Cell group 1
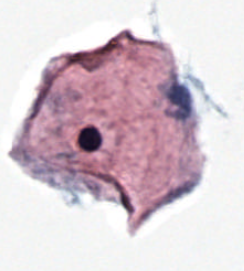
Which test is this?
Cervical Pap test under the microscope.
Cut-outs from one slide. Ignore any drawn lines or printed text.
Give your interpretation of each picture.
Seen here: superficial squamous cell(s) (category: normal cellular component).
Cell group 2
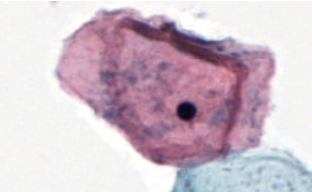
This shows superficial squamous cell(s).
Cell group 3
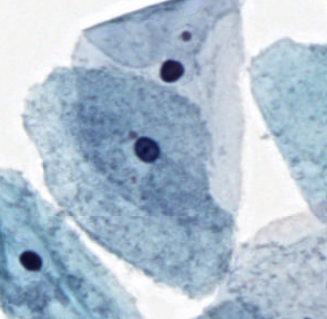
Gardnerella vaginalis.
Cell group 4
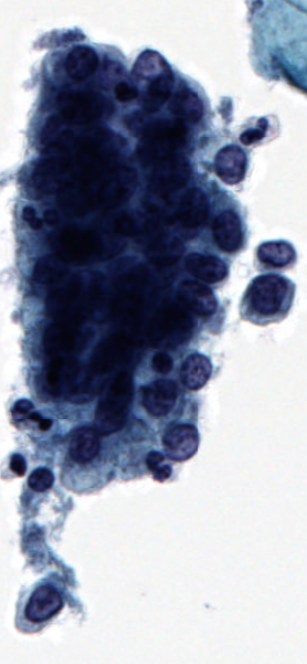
Read as high-grade squamous intraepithelial lesion (HSIL).
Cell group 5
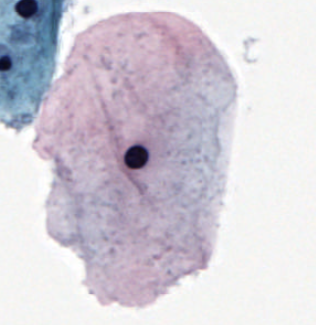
Superficial squamous cell(s). Category: normal cellular component.